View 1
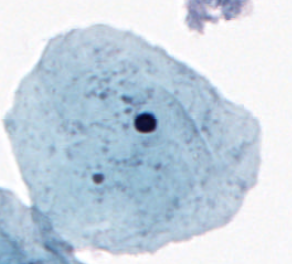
Cervical cytology, Papanicolaou stain.
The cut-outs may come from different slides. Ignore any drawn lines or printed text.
Finding: superficial squamous cell(s)
Category: normal cellular component
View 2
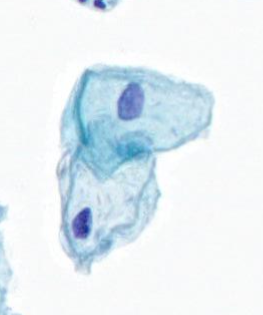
Finding: atypical squamous cells of undetermined significance (ASC-US)
Category: epithelial cell abnormality, squamous
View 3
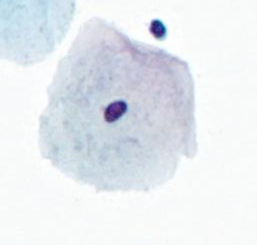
Finding: superficial squamous cell(s)
Category: normal cellular component
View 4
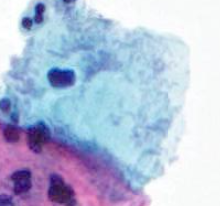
Finding: Gardnerella vaginalis (shift in flora suggestive of bacterial vaginosis)
Category: organism
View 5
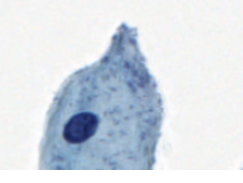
Finding: intermediate squamous cell(s)
Category: normal cellular component